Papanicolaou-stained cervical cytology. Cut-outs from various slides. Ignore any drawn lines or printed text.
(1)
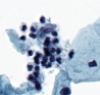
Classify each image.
Interpretation: polymorphonuclear neutrophil(s).
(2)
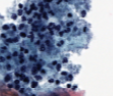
Interpretation: polymorphonuclear neutrophil(s).
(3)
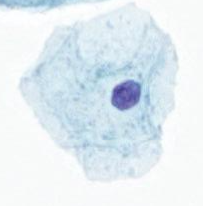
Seen here: intermediate squamous cell(s) (category: normal cellular component).
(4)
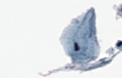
This shows superficial squamous cell(s).
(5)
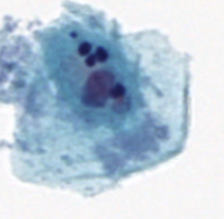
The finding here is superficial squamous cell(s).
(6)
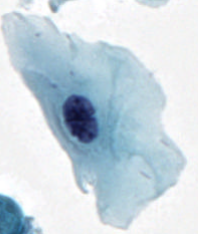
Intermediate squamous cell(s).
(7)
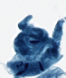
Squamous metaplasia. Category: non-neoplastic finding.
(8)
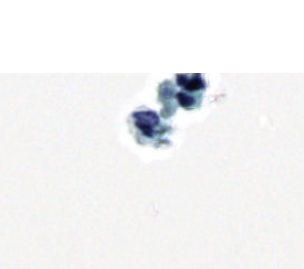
Polymorphonuclear neutrophil(s).